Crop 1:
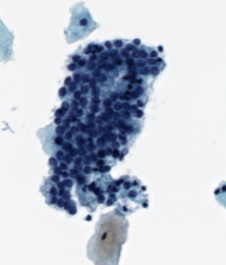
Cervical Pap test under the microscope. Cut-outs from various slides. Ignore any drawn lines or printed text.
Endocervical cell(s). Category: normal cellular component.
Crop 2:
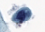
LSIL. Category: epithelial cell abnormality, squamous.
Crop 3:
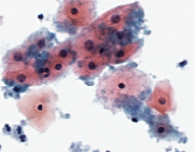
Interpretation: shift in flora suggestive of bacterial vaginosis.
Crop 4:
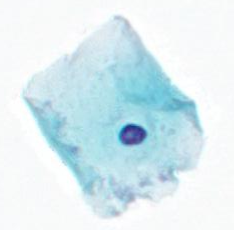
Intermediate squamous cell(s). Category: normal cellular component.